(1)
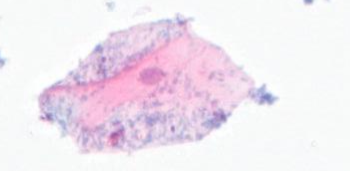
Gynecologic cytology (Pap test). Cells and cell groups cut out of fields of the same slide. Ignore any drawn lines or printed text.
{"finding": "Gardnerella vaginalis", "category": "organism"}
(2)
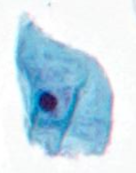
{"finding": "superficial squamous cell(s)", "category": "normal cellular component"}
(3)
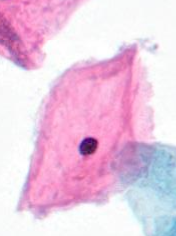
{"finding": "superficial squamous cell(s)", "category": "normal cellular component"}
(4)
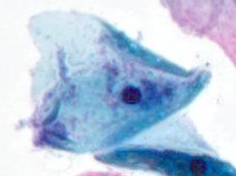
{"finding": "superficial squamous cell(s)", "category": "normal cellular component"}
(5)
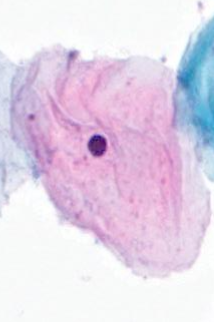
{"finding": "superficial squamous cell(s)", "category": "normal cellular component"}
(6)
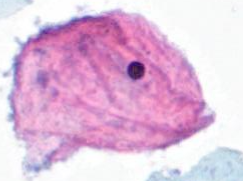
{"finding": "Gardnerella vaginalis", "category": "organism"}